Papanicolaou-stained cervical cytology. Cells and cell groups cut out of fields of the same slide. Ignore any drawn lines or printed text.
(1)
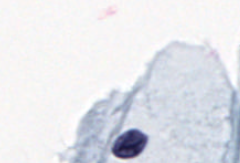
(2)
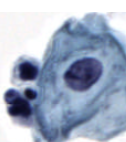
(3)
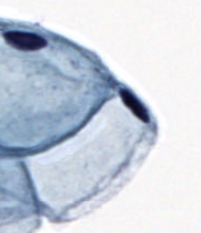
Image 1: intermediate squamous cell(s)
Image 2: parabasal cell(s)
Image 3: superficial squamous cell(s)